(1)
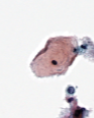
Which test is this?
Cervical cytology, Papanicolaou stain.
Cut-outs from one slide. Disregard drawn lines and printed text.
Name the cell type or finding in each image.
Seen here: superficial squamous cell(s) (category: normal cellular component).
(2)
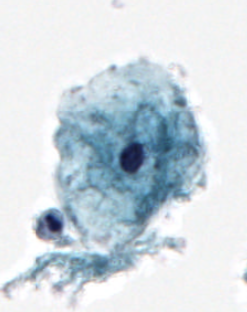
Gardnerella vaginalis (shift in flora suggestive of bacterial vaginosis). Category: organism.
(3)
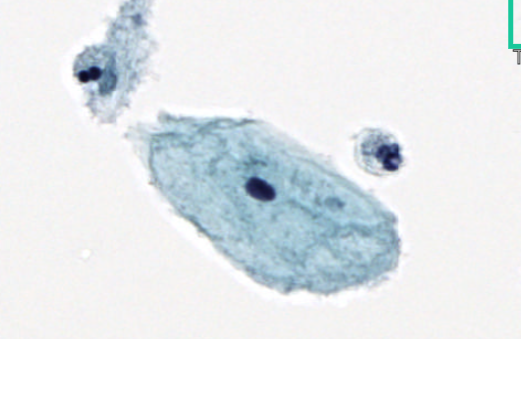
Interpretation: superficial squamous cell(s).
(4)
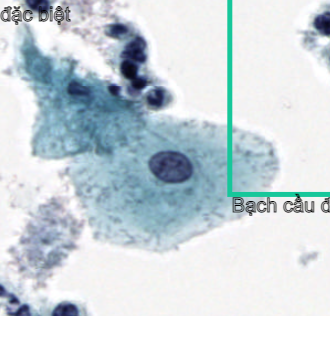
Read as intermediate squamous cell(s).
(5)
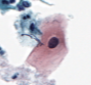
Intermediate squamous cell(s).
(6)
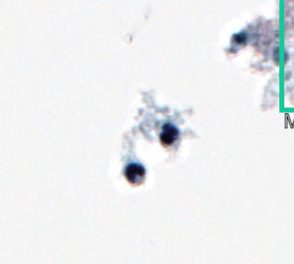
Interpretation: neutrophil(s).
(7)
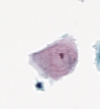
This shows superficial squamous cell(s).
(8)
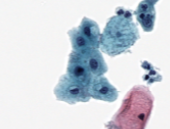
Intermediate squamous cell(s). Category: normal cellular component.